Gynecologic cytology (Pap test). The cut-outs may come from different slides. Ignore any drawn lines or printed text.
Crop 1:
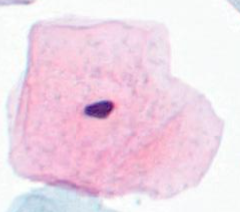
Finding: superficial squamous cell(s)
Category: normal cellular component
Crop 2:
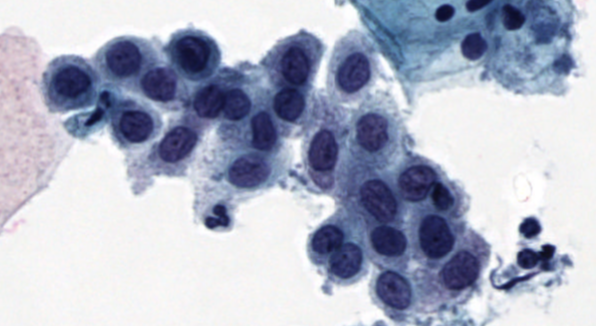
Finding: squamous metaplasia
Category: non-neoplastic finding
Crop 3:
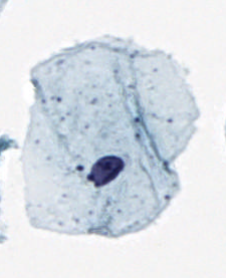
Finding: intermediate squamous cell(s)
Category: normal cellular component
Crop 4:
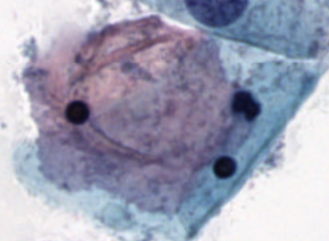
Finding: superficial squamous cell(s)
Category: normal cellular component